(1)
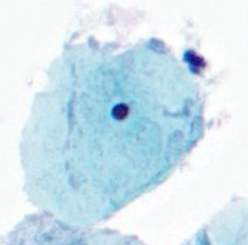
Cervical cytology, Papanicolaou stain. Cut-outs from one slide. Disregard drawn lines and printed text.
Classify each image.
The finding here is superficial squamous cell(s).
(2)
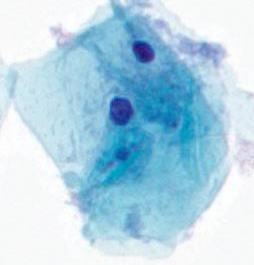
Interpretation: intermediate squamous cell(s).
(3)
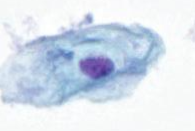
Intermediate squamous cell(s).
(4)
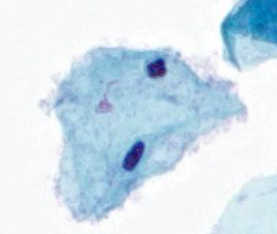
The finding here is superficial squamous cell(s).